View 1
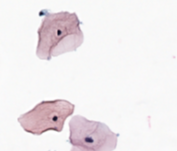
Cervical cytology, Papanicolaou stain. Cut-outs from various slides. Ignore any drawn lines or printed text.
{"finding": "superficial squamous cell(s)", "category": "normal cellular component"}
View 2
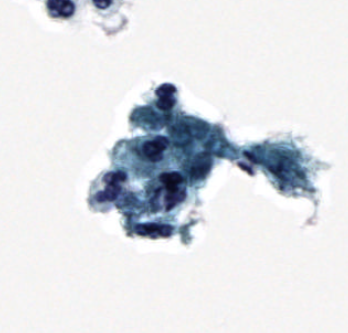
{"finding": "neutrophil(s)"}